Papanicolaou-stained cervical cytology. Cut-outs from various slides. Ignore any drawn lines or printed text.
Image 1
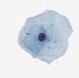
Finding: intermediate squamous cell(s)
Category: normal cellular component
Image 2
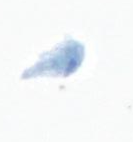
Finding: Trichomonas vaginalis
Category: organism
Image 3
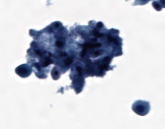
Finding: parabasal cell(s)
Category: normal cellular component
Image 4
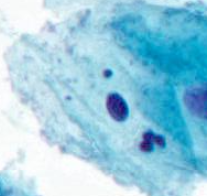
Finding: superficial squamous cell(s)
Category: normal cellular component
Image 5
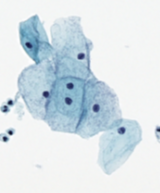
Finding: superficial squamous cell(s)
Category: normal cellular component